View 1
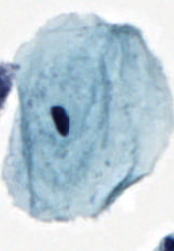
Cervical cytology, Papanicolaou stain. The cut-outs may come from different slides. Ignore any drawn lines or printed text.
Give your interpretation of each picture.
Superficial squamous cell(s).
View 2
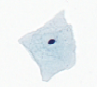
Read as superficial squamous cell(s).
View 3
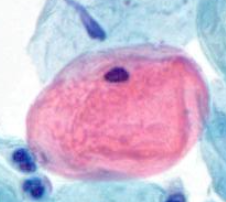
Superficial squamous cell(s). Category: normal cellular component.
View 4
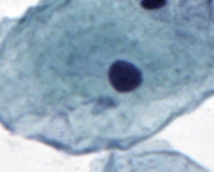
Interpretation: superficial squamous cell(s).
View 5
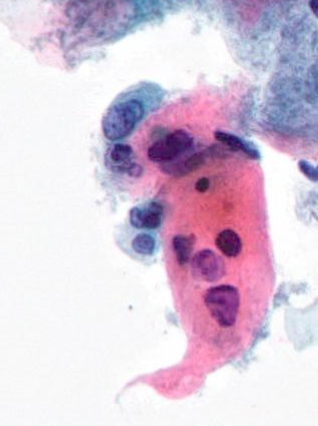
Squamous cell carcinoma. Category: epithelial cell abnormality, squamous.
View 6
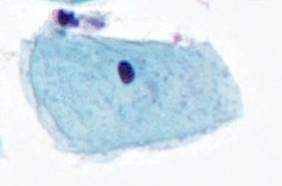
Seen here: superficial squamous cell(s) (category: normal cellular component).
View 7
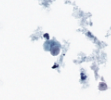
Interpretation: Trichomonas vaginalis.
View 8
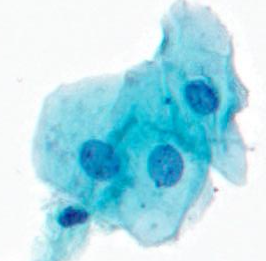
Interpretation: intermediate squamous cell(s).